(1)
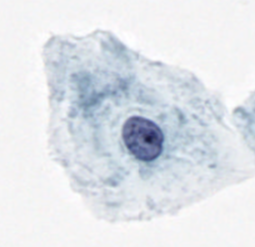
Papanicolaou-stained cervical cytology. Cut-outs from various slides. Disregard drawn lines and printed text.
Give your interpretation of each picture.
This shows intermediate squamous cell(s).
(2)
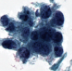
Seen here: HSIL (category: epithelial cell abnormality, squamous).
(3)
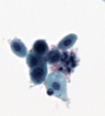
Seen here: parabasal cell(s) (category: normal cellular component).
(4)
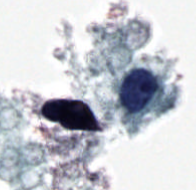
Interpretation: HSIL.